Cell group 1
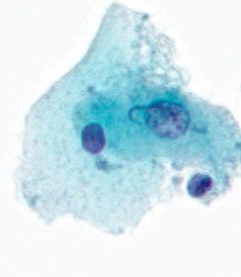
Cervical cytology, Papanicolaou stain.
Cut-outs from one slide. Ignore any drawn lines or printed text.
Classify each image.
This shows atypical squamous cells of undetermined significance (ASC-US).
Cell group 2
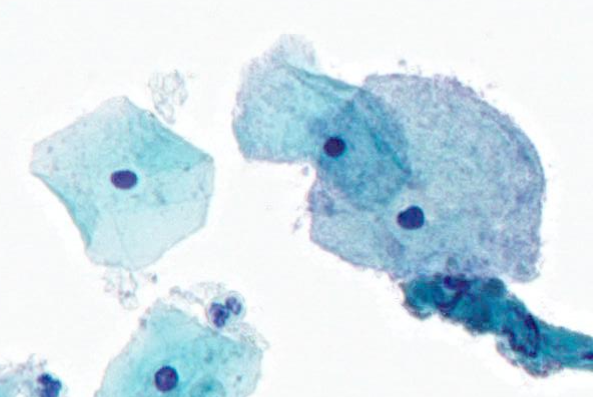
Gardnerella vaginalis (shift in flora suggestive of bacterial vaginosis). Category: organism.
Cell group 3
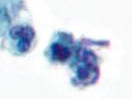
This shows neutrophil(s).
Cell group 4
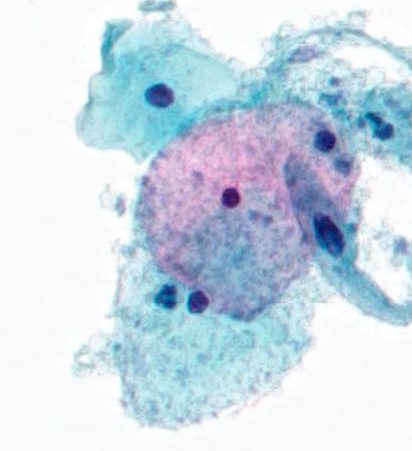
Interpretation: superficial squamous cell(s).
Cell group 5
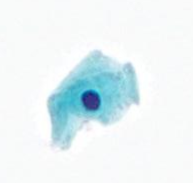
Intermediate squamous cell(s). Category: normal cellular component.